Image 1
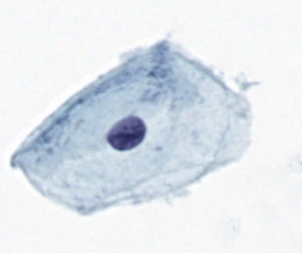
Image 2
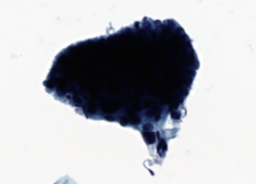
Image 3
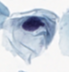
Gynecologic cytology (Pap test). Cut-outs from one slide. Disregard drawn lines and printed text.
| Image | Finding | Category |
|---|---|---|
| 1 | intermediate squamous cell(s) | normal cellular component |
| 2 | ASC-H | epithelial cell abnormality, squamous |
| 3 | low-grade squamous intraepithelial lesion (LSIL) | epithelial cell abnormality, squamous |